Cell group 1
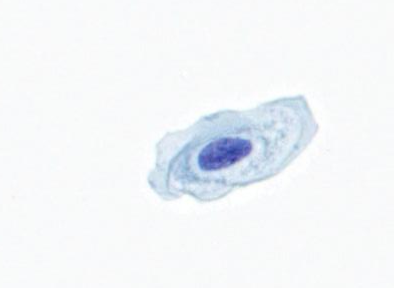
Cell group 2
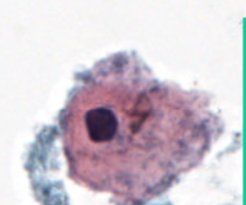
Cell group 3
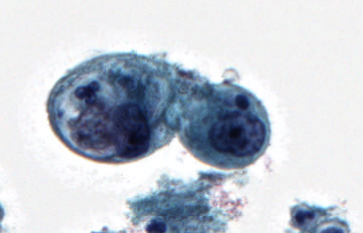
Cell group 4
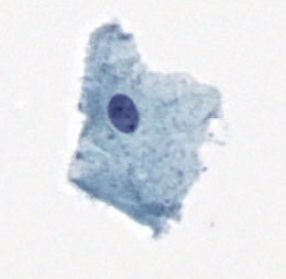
Papanicolaou-stained cervical cytology.
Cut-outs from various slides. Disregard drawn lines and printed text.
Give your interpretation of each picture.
Cell group 1: ASC-US
Cell group 2: superficial squamous cell(s)
Cell group 3: HSIL
Cell group 4: intermediate squamous cell(s)